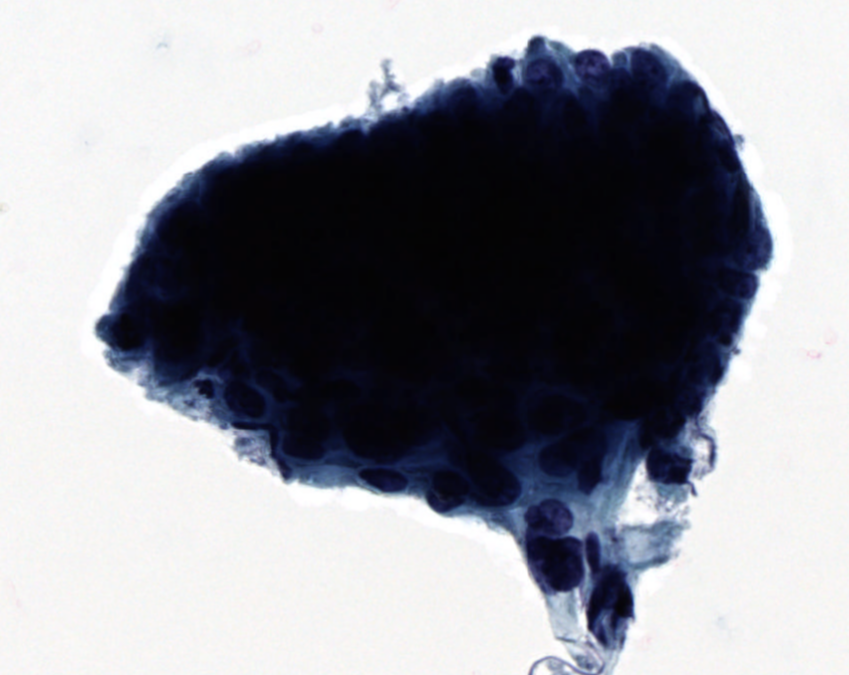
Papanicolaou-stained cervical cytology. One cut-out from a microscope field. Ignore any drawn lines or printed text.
This shows ASC-H.